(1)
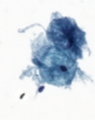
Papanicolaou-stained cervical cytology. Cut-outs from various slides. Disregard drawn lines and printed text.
{"finding": "Gardnerella vaginalis", "category": "organism"}
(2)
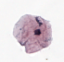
{"finding": "superficial squamous cell(s)", "category": "normal cellular component"}
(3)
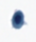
{"finding": "squamous metaplasia", "category": "non-neoplastic finding"}
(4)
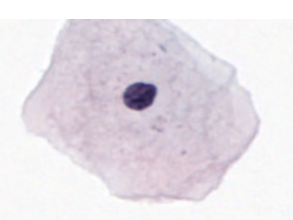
{"finding": "superficial squamous cell(s)", "category": "normal cellular component"}
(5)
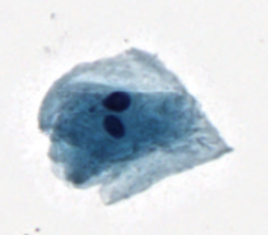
{"finding": "superficial squamous cell(s)", "category": "normal cellular component"}